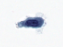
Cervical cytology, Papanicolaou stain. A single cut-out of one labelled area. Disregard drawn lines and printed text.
This shows HSIL.